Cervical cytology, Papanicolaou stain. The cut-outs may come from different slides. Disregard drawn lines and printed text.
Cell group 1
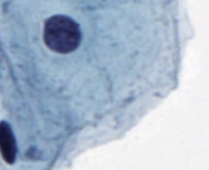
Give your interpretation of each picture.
Intermediate squamous cell(s).
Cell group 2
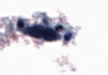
The finding here is HSV-infected cell(s).
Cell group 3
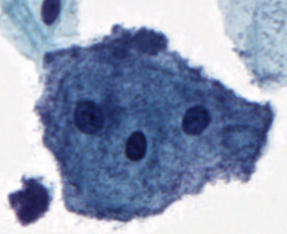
Seen here: Gardnerella vaginalis (shift in flora suggestive of bacterial vaginosis) (category: organism).
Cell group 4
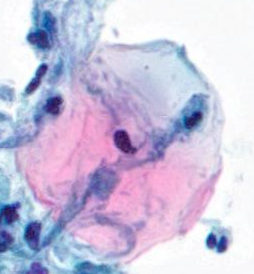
Interpretation: superficial squamous cell(s).
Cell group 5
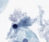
Trichomonas vaginalis.
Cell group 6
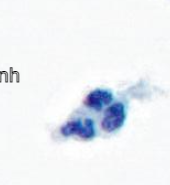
Read as neutrophil(s).